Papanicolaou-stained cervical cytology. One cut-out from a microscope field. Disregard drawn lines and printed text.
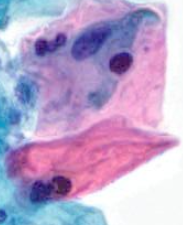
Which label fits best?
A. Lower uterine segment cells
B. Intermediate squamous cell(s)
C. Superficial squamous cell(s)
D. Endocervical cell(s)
C. Superficial squamous cell(s)